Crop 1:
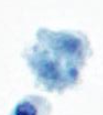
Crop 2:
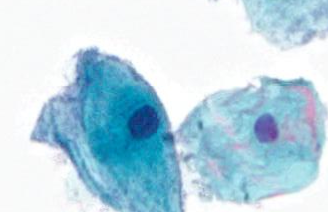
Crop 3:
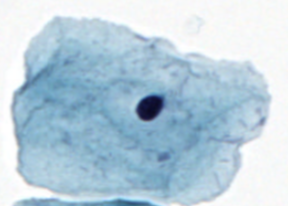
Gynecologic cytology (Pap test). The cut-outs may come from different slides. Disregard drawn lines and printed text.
Crop 1: Trichomonas vaginalis
Crop 2: shift in flora suggestive of bacterial vaginosis
Crop 3: superficial squamous cell(s)